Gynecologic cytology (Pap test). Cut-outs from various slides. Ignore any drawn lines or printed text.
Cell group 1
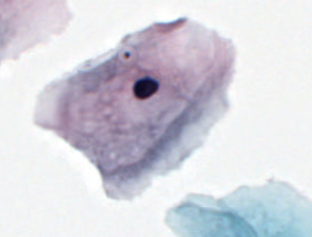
Read as superficial squamous cell(s).
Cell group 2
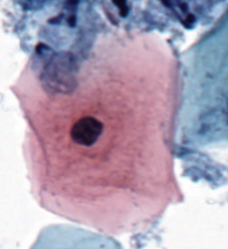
Seen here: superficial squamous cell(s) (category: normal cellular component).
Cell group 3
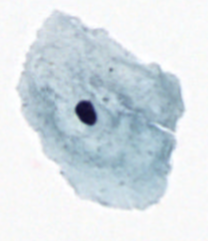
Seen here: superficial squamous cell(s) (category: normal cellular component).
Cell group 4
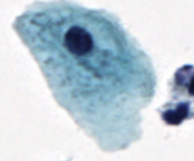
The finding here is superficial squamous cell(s).
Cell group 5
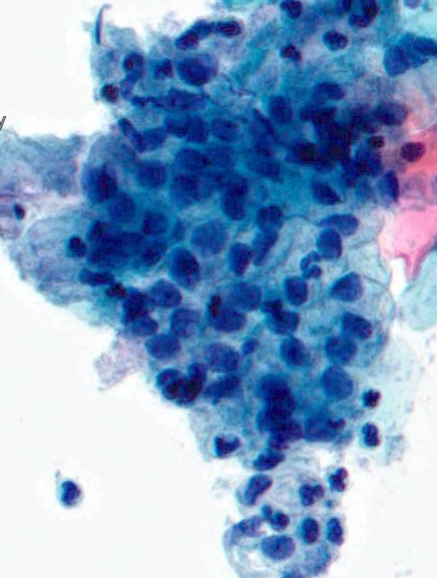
The finding here is endocervical cell(s).